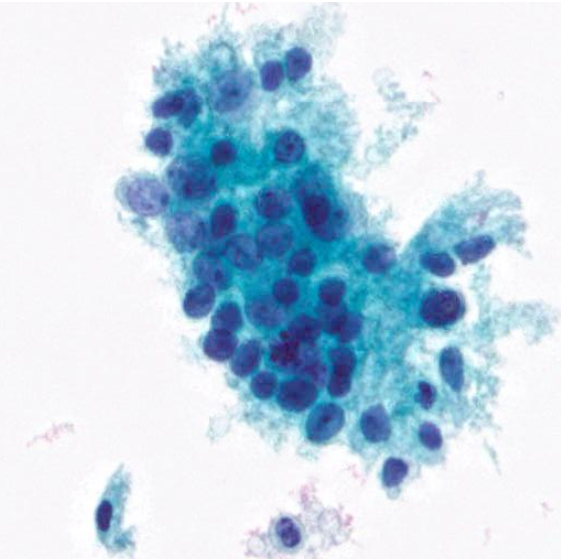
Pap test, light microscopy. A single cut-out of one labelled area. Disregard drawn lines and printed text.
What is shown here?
Interpretation: endocervical glandular cell(s).